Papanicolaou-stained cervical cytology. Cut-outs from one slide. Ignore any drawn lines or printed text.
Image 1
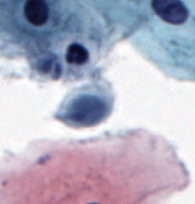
This shows Trichomonas vaginalis.
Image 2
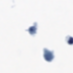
Seen here: Trichomonas vaginalis (category: organism).
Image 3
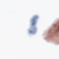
Read as Trichomonas vaginalis.
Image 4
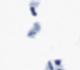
The finding here is Trichomonas vaginalis.